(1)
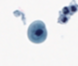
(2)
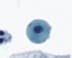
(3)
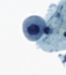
Gynecologic cytology (Pap test).
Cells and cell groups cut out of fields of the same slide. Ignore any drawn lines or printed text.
Image 1: squamous metaplasia
Image 2: squamous metaplasia
Image 3: squamous metaplasia